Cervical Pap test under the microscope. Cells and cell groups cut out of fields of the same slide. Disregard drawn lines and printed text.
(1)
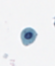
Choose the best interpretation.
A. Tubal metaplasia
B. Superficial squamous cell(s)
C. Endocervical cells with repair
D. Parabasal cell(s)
D. Parabasal cell(s)
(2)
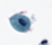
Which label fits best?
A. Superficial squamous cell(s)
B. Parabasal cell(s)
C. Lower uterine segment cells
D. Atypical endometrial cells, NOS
B. Parabasal cell(s)
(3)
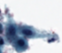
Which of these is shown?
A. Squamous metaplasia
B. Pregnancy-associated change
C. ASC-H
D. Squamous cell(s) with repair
A. Squamous metaplasia